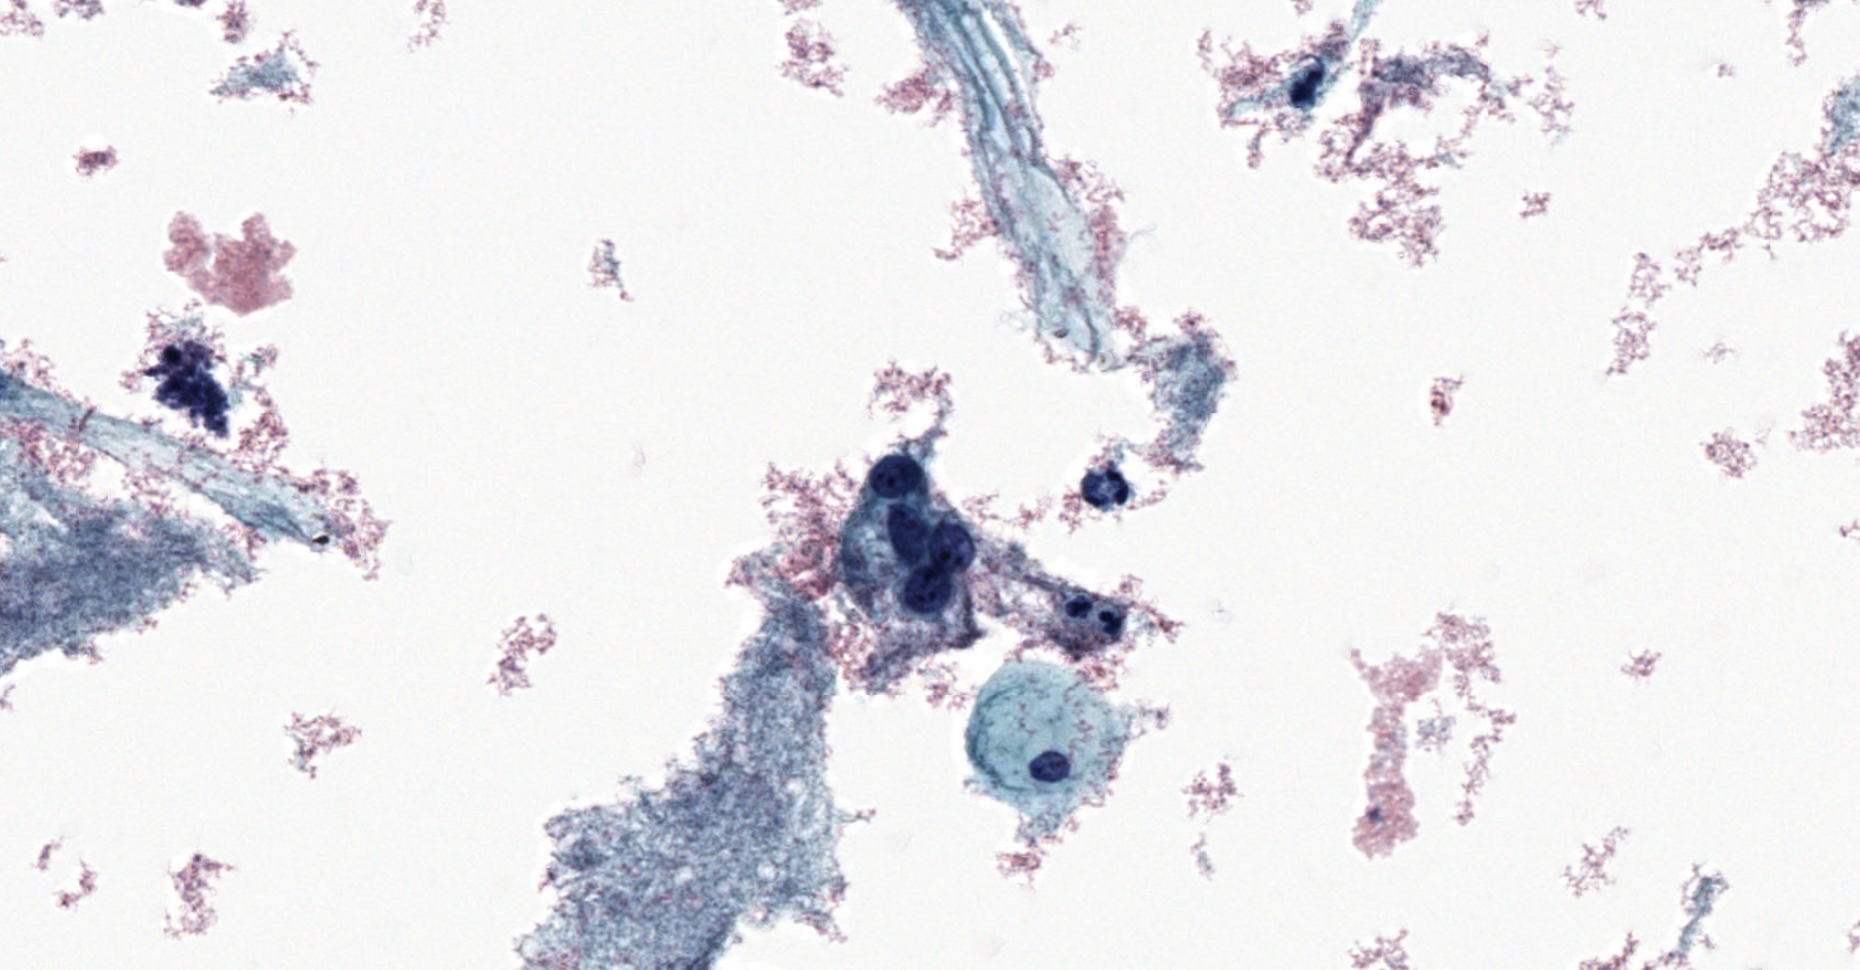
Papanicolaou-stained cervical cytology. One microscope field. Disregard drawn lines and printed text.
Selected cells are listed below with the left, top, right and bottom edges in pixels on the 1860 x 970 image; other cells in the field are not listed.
- left=972, top=659, right=1235, bottom=860: intermediate squamous cell(s)